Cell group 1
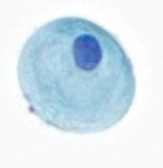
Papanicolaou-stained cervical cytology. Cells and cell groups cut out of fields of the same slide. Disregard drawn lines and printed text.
{"finding": "parabasal cell(s)", "category": "normal cellular component"}
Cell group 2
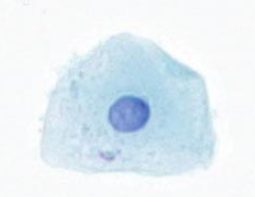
{"finding": "intermediate squamous cell(s)", "category": "normal cellular component"}
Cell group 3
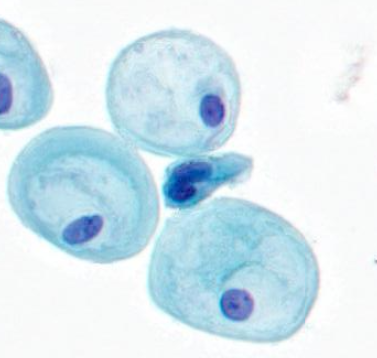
{"finding": "intermediate squamous cell(s)", "category": "normal cellular component"}